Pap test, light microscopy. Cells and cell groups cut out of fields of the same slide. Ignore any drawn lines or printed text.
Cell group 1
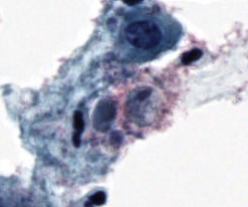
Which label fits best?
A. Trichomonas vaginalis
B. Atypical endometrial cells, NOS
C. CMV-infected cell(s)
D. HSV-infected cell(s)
A. Trichomonas vaginalis
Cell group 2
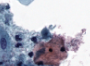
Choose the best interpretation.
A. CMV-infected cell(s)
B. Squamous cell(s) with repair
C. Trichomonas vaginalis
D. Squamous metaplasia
C. Trichomonas vaginalis
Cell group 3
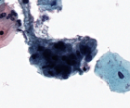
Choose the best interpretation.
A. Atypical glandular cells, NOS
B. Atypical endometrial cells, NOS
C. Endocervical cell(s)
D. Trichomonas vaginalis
C. Endocervical cell(s)